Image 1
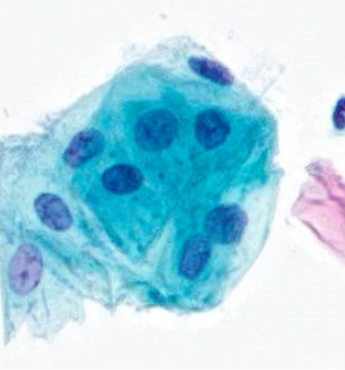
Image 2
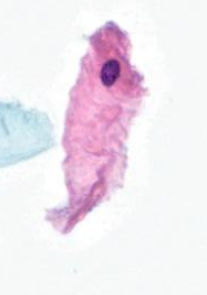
Cervical cytology, Papanicolaou stain.
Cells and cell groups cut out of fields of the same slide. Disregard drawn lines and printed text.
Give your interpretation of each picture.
Image 1: atypical squamous cells of undetermined significance (ASC-US)
Image 2: superficial squamous cell(s)